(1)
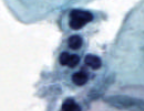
Gynecologic cytology (Pap test).
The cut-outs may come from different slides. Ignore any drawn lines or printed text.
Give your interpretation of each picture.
Polymorphonuclear neutrophil(s).
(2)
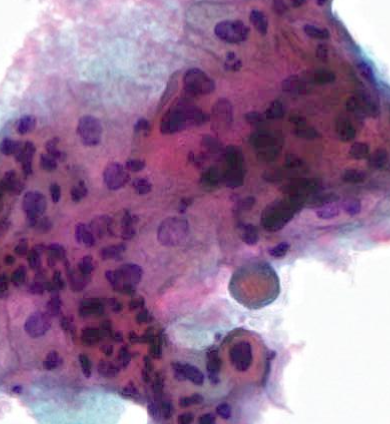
This shows squamous cell carcinoma (SCC).
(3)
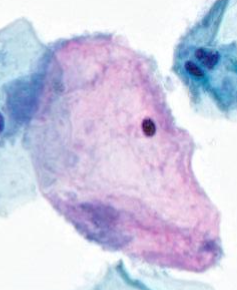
Seen here: superficial squamous cell(s) (category: normal cellular component).
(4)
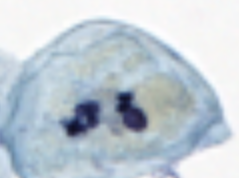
Interpretation: superficial squamous cell(s).